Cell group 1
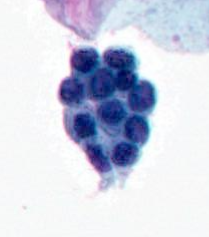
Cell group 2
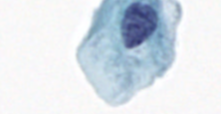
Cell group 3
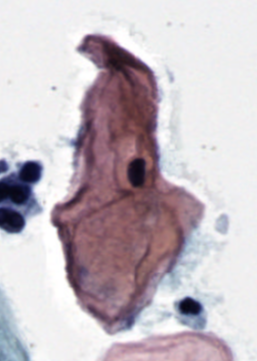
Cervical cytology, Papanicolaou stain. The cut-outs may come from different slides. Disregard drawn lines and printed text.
{"cell_group_1": "HSIL", "cell_group_2": "parabasal cell(s)", "cell_group_3": "superficial squamous cell(s)"}